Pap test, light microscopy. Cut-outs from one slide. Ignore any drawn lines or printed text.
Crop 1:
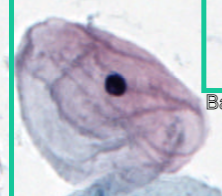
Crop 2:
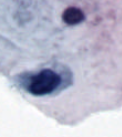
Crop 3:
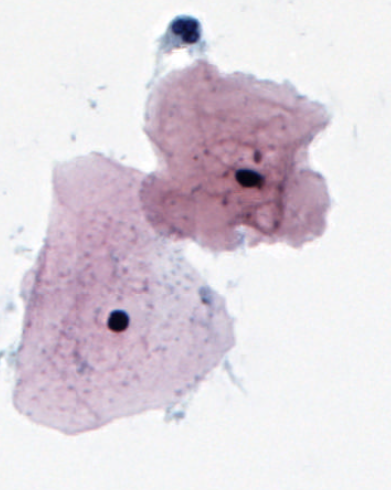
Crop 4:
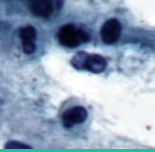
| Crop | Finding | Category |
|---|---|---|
| 1 | superficial squamous cell(s) | normal cellular component |
| 2 | polymorphonuclear neutrophil(s) | - |
| 3 | superficial squamous cell(s) | normal cellular component |
| 4 | polymorphonuclear neutrophil(s) | - |